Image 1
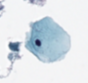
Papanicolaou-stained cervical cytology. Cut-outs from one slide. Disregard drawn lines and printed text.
Superficial squamous cell(s).
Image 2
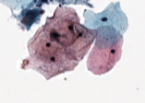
The finding here is superficial squamous cell(s).
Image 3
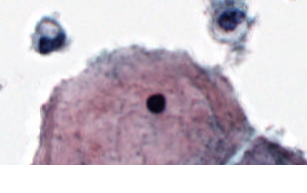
Read as superficial squamous cell(s).
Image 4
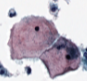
The finding here is superficial squamous cell(s).
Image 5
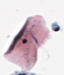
Superficial squamous cell(s). Category: normal cellular component.
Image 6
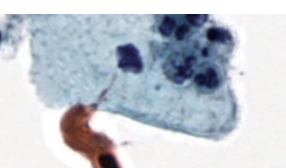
Interpretation: intermediate squamous cell(s).